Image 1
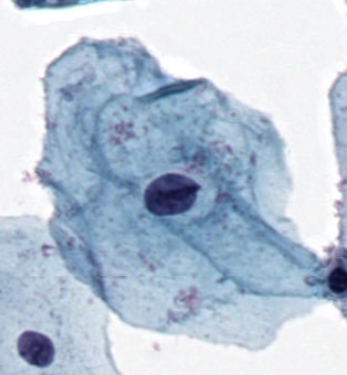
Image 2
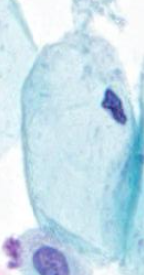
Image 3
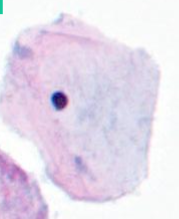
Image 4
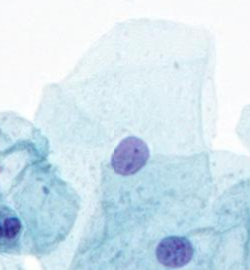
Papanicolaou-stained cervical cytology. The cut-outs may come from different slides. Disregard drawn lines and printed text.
Image 1: intermediate squamous cell(s)
Image 2: superficial squamous cell(s)
Image 3: superficial squamous cell(s)
Image 4: intermediate squamous cell(s)